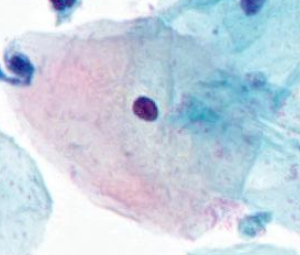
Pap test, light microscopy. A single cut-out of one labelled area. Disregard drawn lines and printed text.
Superficial squamous cell(s). Category: normal cellular component.